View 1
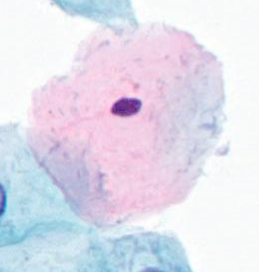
Papanicolaou-stained cervical cytology.
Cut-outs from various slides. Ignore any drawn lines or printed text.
Finding: superficial squamous cell(s)
Category: normal cellular component
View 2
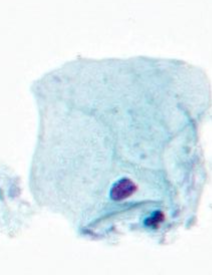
Finding: superficial squamous cell(s)
Category: normal cellular component